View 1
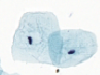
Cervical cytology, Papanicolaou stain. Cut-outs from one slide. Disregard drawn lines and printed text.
Finding: superficial squamous cell(s)
Category: normal cellular component
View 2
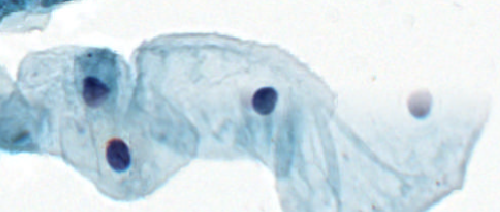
Finding: intermediate squamous cell(s)
Category: normal cellular component
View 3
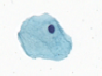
Finding: superficial squamous cell(s)
Category: normal cellular component